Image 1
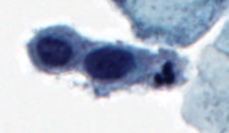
Papanicolaou-stained cervical cytology.
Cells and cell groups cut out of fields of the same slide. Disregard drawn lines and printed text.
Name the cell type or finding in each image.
The finding here is squamous metaplasia.
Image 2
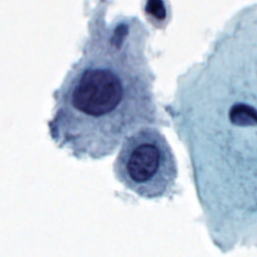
This shows squamous metaplasia.
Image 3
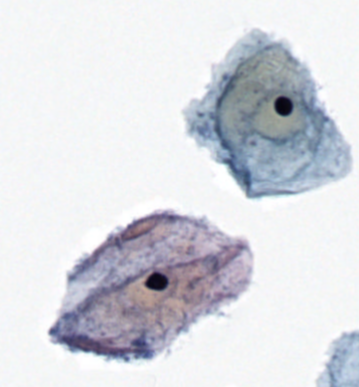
Superficial squamous cell(s).